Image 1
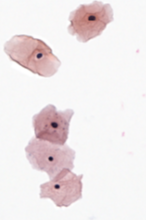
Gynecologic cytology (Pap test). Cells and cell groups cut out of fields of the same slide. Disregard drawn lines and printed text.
The finding here is superficial squamous cell(s).
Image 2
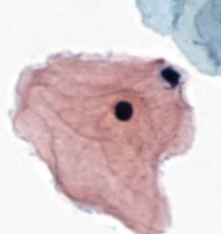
The finding here is superficial squamous cell(s).
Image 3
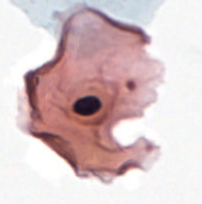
Superficial squamous cell(s). Category: normal cellular component.
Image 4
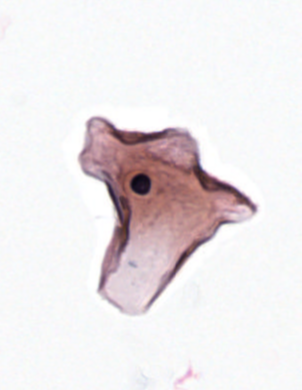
Interpretation: superficial squamous cell(s).
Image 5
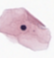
Seen here: superficial squamous cell(s) (category: normal cellular component).
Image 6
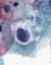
The finding here is low-grade squamous intraepithelial lesion (LSIL).